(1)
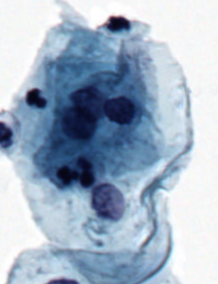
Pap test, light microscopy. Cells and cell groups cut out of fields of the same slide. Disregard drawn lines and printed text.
Finding: intermediate squamous cell(s)
Category: normal cellular component
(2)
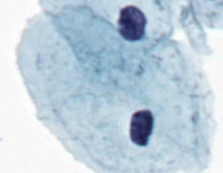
Finding: intermediate squamous cell(s)
Category: normal cellular component
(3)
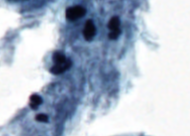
Finding: polymorphonuclear neutrophil(s)
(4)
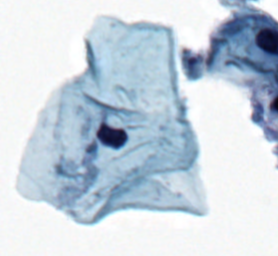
Finding: superficial squamous cell(s)
Category: normal cellular component